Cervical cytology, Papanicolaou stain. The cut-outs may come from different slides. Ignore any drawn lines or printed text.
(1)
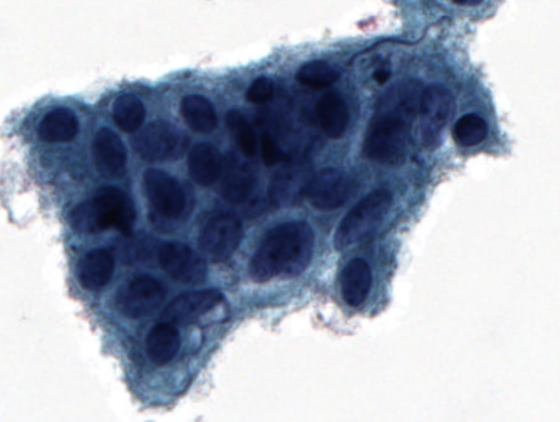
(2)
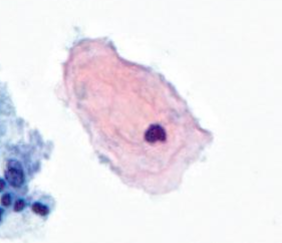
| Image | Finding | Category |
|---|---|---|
| 1 | parabasal cell(s) | normal cellular component |
| 2 | superficial squamous cell(s) | normal cellular component |